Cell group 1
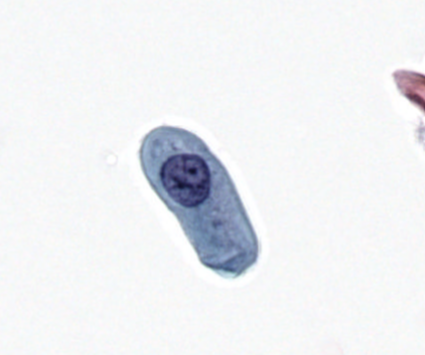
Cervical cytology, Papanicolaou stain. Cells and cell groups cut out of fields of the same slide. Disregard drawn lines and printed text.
Interpretation: squamous cell(s) with repair.
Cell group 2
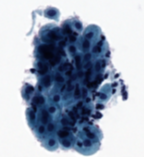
Interpretation: parabasal cell(s).
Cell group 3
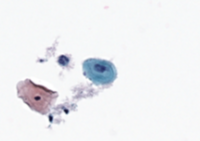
This shows intermediate squamous cell(s).
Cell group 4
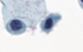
The finding here is high-grade squamous intraepithelial lesion (HSIL).
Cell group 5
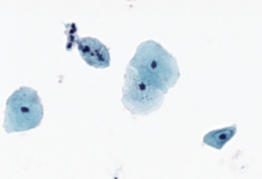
Interpretation: intermediate squamous cell(s).
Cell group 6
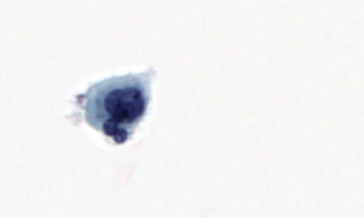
This shows atypical squamous cells, cannot exclude HSIL (ASC-H).
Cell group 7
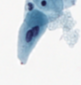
This shows LSIL.
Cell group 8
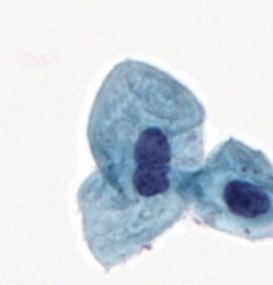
LSIL. Category: epithelial cell abnormality, squamous.